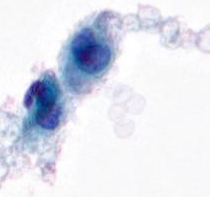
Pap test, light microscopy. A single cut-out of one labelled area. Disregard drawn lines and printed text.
{"finding": "HSIL", "category": "epithelial cell abnormality, squamous"}